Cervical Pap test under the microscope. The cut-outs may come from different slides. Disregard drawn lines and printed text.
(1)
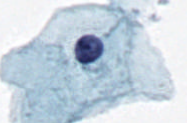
Finding: intermediate squamous cell(s)
Category: normal cellular component
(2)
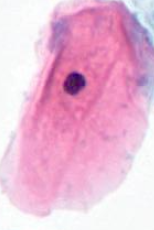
Finding: superficial squamous cell(s)
Category: normal cellular component
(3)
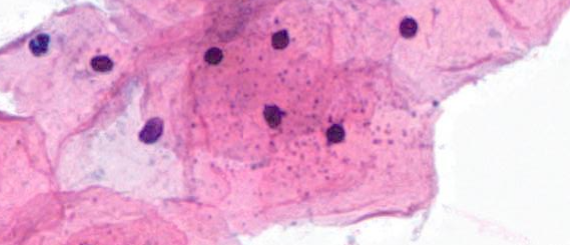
Finding: superficial squamous cell(s)
Category: normal cellular component
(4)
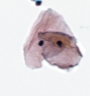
Finding: superficial squamous cell(s)
Category: normal cellular component
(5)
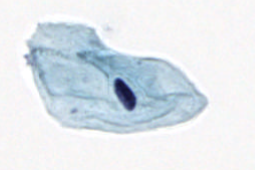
Finding: intermediate squamous cell(s)
Category: normal cellular component